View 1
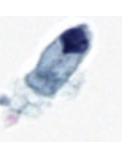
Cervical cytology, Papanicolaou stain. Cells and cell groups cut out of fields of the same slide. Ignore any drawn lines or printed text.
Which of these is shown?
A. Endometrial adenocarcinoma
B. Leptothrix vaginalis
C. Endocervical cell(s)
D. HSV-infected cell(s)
C. Endocervical cell(s)
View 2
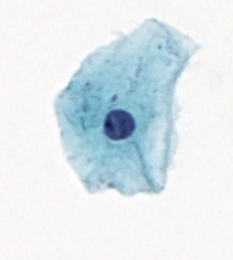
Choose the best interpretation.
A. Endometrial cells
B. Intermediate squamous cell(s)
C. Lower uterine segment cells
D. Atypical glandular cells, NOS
B. Intermediate squamous cell(s)